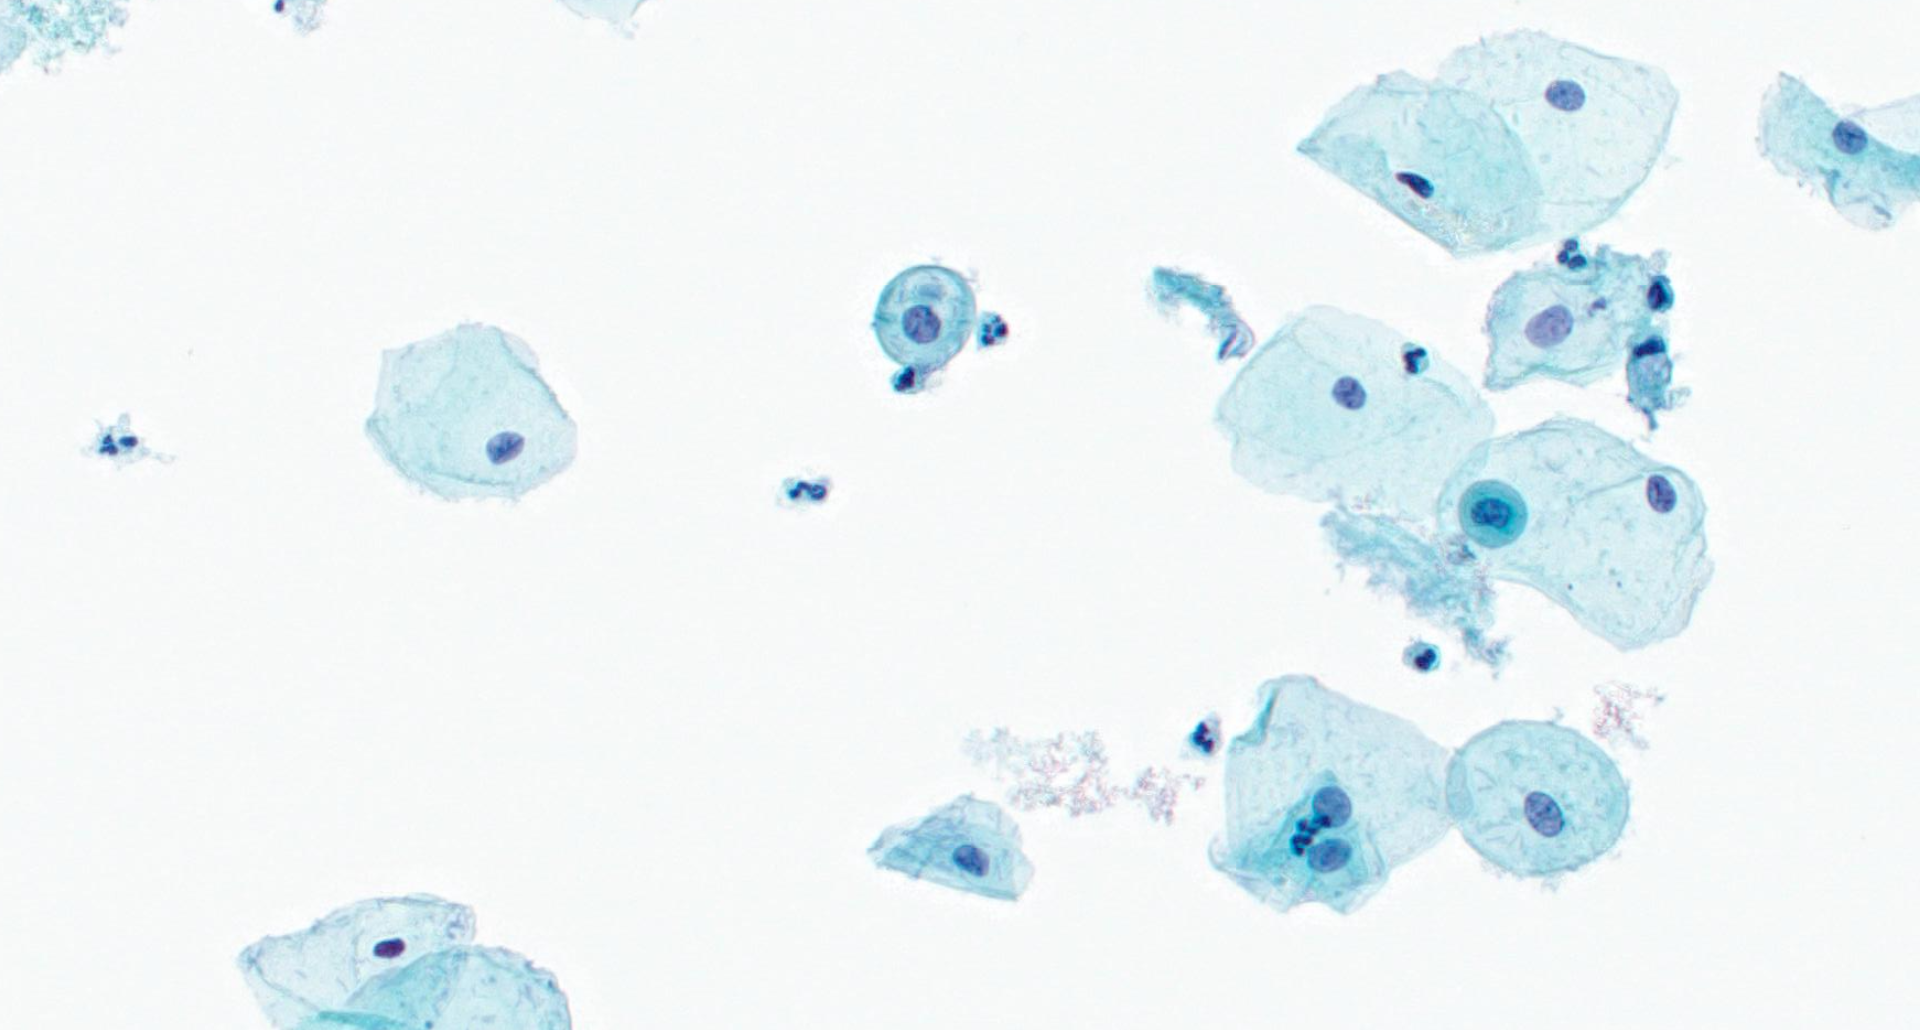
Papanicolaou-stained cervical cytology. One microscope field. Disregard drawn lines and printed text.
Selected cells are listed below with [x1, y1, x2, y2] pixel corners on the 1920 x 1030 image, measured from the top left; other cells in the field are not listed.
- [839, 241, 1040, 403]: squamous metaplasia